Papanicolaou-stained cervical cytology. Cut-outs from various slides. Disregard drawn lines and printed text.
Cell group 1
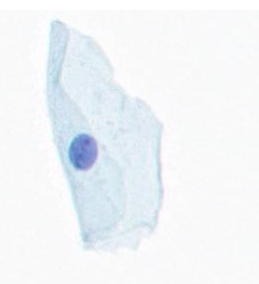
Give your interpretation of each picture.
The finding here is intermediate squamous cell(s).
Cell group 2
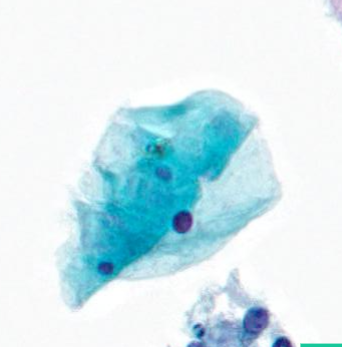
This shows superficial squamous cell(s).
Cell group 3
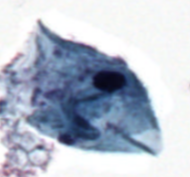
The finding here is intermediate squamous cell(s).
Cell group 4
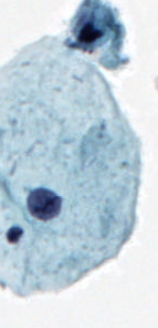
This shows intermediate squamous cell(s).